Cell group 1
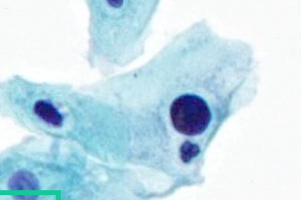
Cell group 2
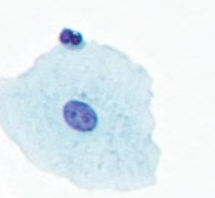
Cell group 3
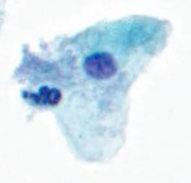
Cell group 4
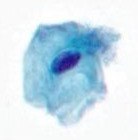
Cervical cytology, Papanicolaou stain.
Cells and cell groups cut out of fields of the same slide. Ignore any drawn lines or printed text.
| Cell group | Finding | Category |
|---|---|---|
| 1 | atypical squamous cells of undetermined significance (ASC-US) | epithelial cell abnormality, squamous |
| 2 | intermediate squamous cell(s) | normal cellular component |
| 3 | intermediate squamous cell(s) | normal cellular component |
| 4 | intermediate squamous cell(s) | normal cellular component |